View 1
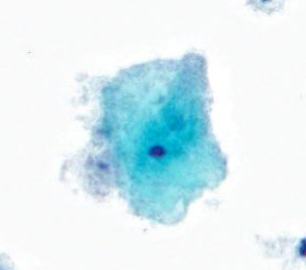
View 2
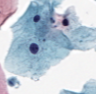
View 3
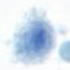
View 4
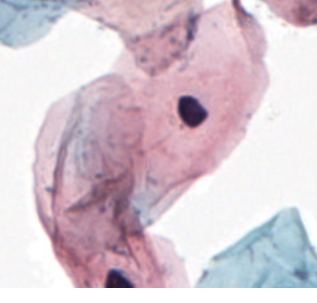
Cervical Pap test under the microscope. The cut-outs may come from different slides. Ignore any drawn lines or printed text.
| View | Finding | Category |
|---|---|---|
| 1 | superficial squamous cell(s) | normal cellular component |
| 2 | shift in flora suggestive of bacterial vaginosis | organism |
| 3 | Trichomonas vaginalis | organism |
| 4 | superficial squamous cell(s) | normal cellular component |